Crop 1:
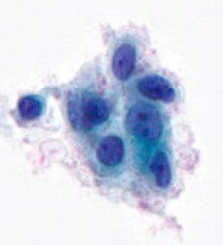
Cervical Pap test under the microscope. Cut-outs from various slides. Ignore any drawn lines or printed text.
Finding: high-grade squamous intraepithelial lesion (HSIL)
Category: epithelial cell abnormality, squamous
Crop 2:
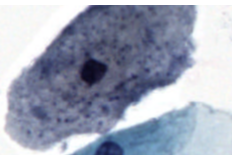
Finding: superficial squamous cell(s)
Category: normal cellular component